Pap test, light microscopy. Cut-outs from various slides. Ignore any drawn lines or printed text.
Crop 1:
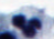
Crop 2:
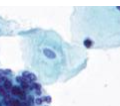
{"crop_1": "neutrophil(s)", "crop_2": "intermediate squamous cell(s)"}